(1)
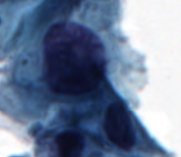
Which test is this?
Gynecologic cytology (Pap test).
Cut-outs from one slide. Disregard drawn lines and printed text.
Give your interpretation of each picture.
This shows atypical squamous cells of undetermined significance (ASC-US).
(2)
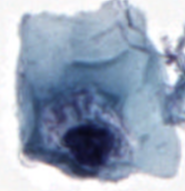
This shows atypical squamous cells of undetermined significance (ASC-US).
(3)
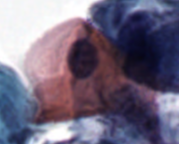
Seen here: keratotic change (category: non-neoplastic finding).
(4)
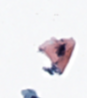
Keratotic change.
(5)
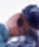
Keratotic change. Category: non-neoplastic finding.
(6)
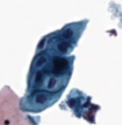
Read as atypical squamous cells of undetermined significance (ASC-US).